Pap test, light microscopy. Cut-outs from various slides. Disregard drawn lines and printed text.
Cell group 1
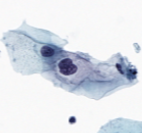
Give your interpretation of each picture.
This shows atypical squamous cells of undetermined significance (ASC-US).
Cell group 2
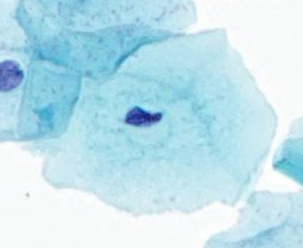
Superficial squamous cell(s).
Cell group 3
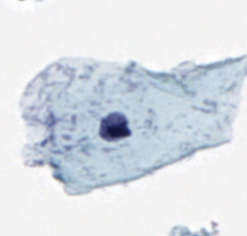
The finding here is intermediate squamous cell(s).
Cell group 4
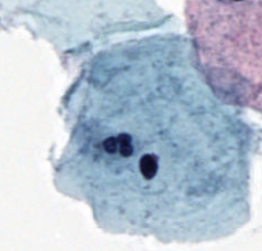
Superficial squamous cell(s). Category: normal cellular component.
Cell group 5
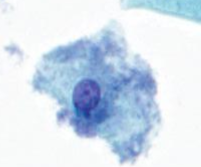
Interpretation: Gardnerella vaginalis.